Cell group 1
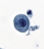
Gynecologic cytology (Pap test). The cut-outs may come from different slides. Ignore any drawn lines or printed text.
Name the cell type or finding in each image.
Basal cell(s).
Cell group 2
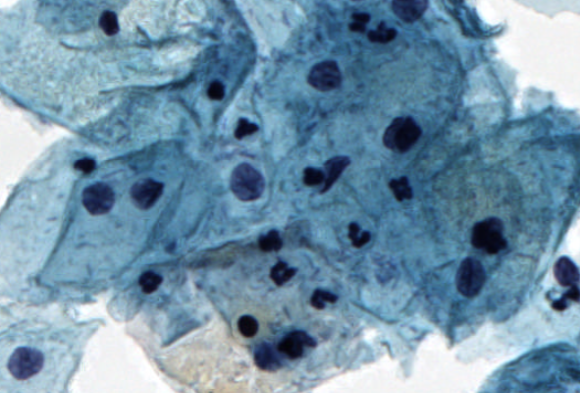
Seen here: intermediate squamous cell(s) (category: normal cellular component).
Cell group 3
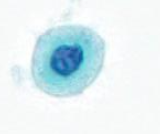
Squamous metaplasia. Category: non-neoplastic finding.
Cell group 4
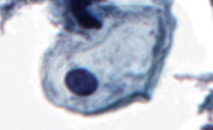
Interpretation: atypical squamous cells of undetermined significance (ASC-US).